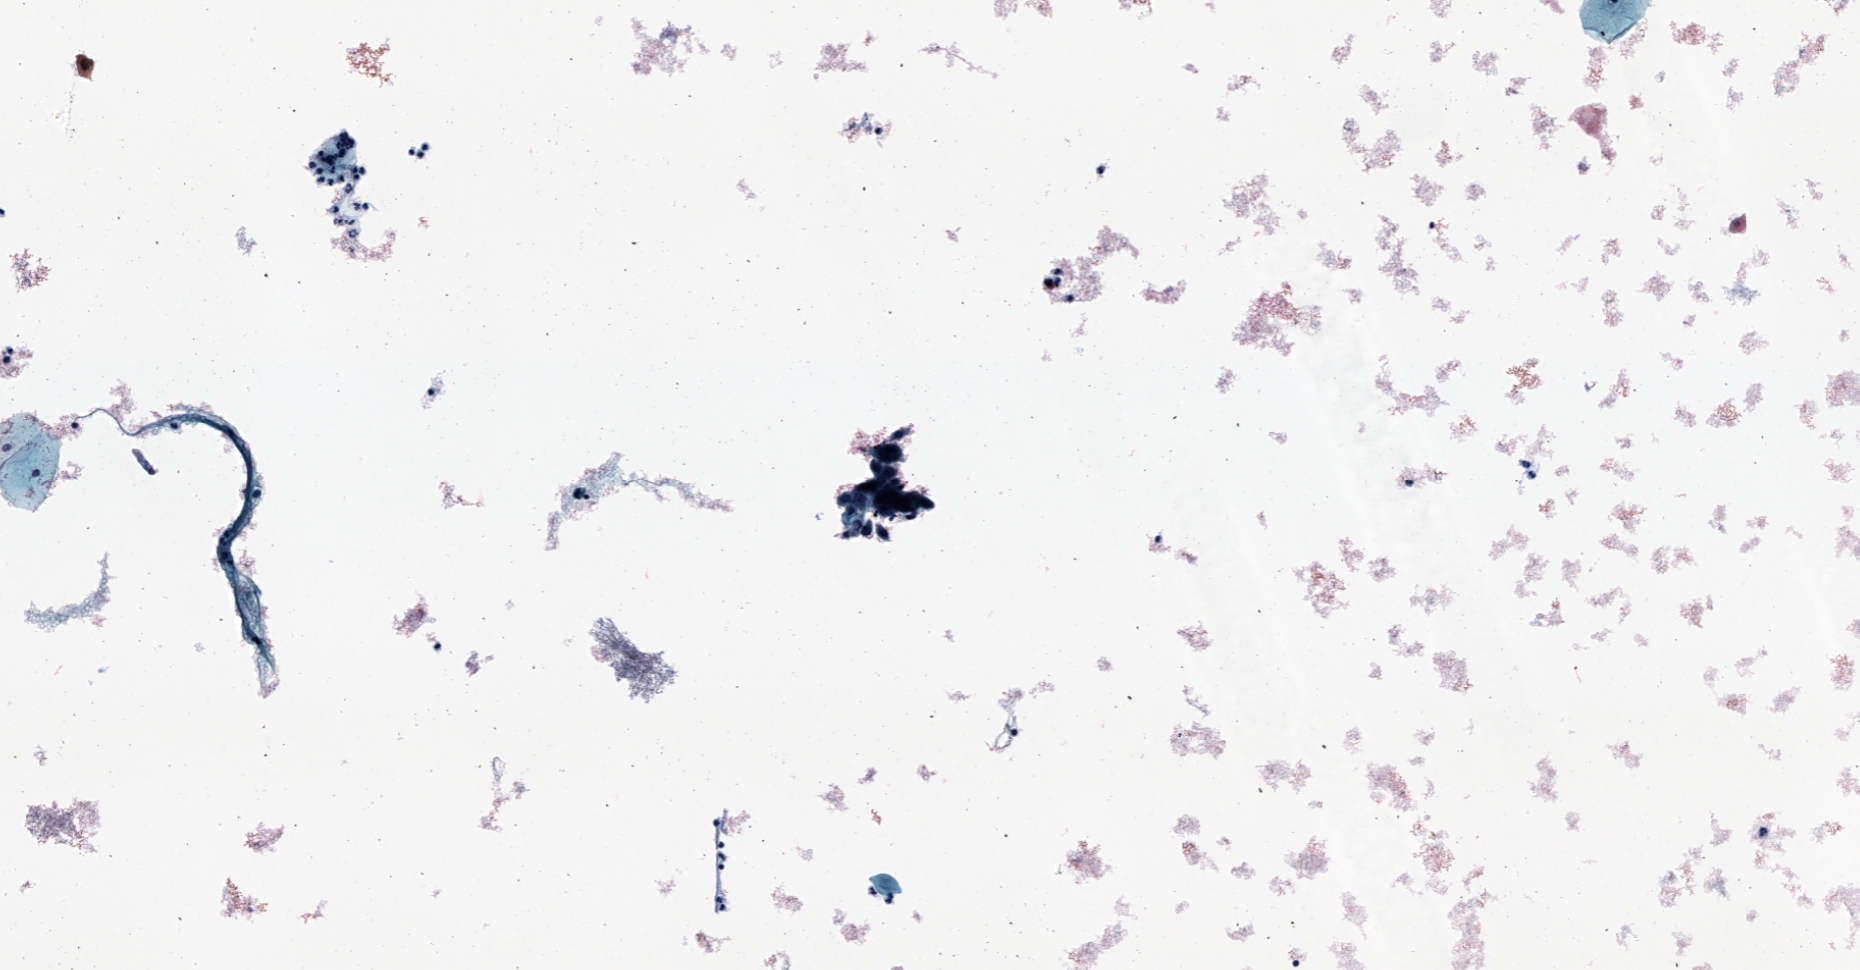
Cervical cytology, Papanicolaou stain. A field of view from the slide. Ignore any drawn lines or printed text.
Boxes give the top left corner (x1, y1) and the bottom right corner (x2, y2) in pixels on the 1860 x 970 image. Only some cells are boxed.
Polymorphonuclear neutrophil(s) at x1=389, y1=115, x2=457, y2=176
Lymphocyte(s) at x1=989, y1=712, x2=1046, y2=769
Polymorphonuclear neutrophil(s) at x1=1069, y1=130, x2=1164, y2=229
Lymphocyte(s) at x1=1407, y1=209, x2=1458, y2=267